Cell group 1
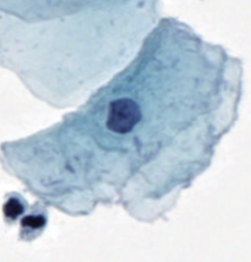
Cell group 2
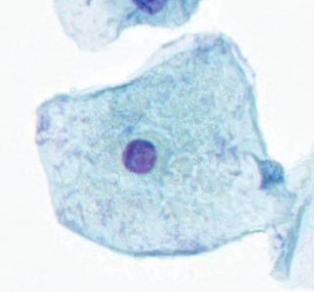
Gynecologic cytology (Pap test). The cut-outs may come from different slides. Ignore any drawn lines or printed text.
Cell group 1: intermediate squamous cell(s)
Cell group 2: intermediate squamous cell(s)